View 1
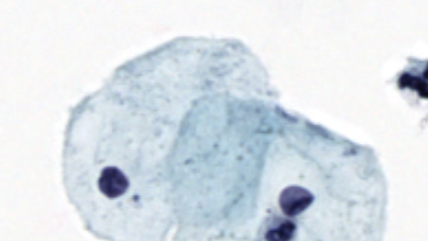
Gynecologic cytology (Pap test).
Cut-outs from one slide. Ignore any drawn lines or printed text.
Seen here: intermediate squamous cell(s) (category: normal cellular component).
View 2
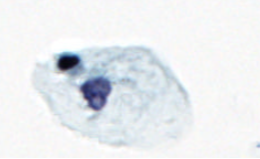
Intermediate squamous cell(s). Category: normal cellular component.
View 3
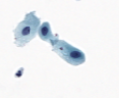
Squamous metaplasia. Category: non-neoplastic finding.